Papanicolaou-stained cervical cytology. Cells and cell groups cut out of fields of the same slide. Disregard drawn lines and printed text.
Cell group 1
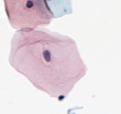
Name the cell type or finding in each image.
This shows superficial squamous cell(s).
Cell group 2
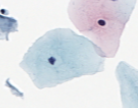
Seen here: superficial squamous cell(s) (category: normal cellular component).
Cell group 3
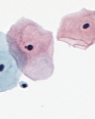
Read as superficial squamous cell(s).
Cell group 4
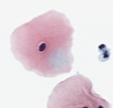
Superficial squamous cell(s). Category: normal cellular component.